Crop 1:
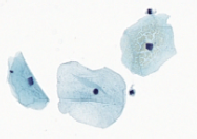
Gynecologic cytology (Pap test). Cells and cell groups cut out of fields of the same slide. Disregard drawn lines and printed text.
Interpretation: superficial squamous cell(s).
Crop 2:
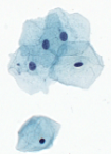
This shows intermediate squamous cell(s).
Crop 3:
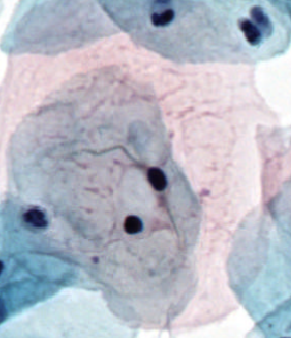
This shows superficial squamous cell(s).
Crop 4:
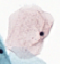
Superficial squamous cell(s).
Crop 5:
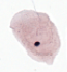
The finding here is superficial squamous cell(s).
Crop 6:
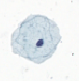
This shows intermediate squamous cell(s).
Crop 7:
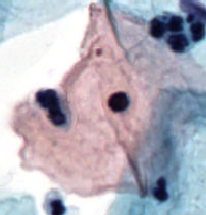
Interpretation: superficial squamous cell(s).
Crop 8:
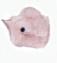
This shows superficial squamous cell(s).